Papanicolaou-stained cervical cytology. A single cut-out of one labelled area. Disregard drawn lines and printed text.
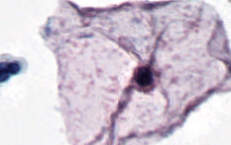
Finding: superficial squamous cell(s)
Category: normal cellular component